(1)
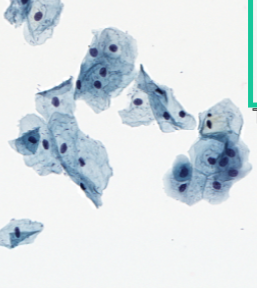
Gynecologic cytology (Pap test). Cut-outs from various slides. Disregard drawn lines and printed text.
Read as intermediate squamous cell(s).
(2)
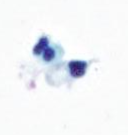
The finding here is neutrophil(s).
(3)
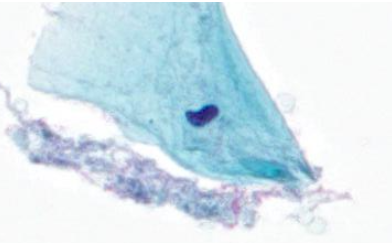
Interpretation: superficial squamous cell(s).
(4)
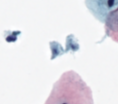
Trichomonas vaginalis.